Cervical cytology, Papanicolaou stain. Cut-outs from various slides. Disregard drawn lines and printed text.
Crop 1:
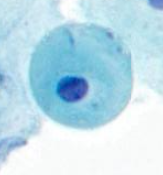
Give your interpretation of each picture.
The finding here is intermediate squamous cell(s).
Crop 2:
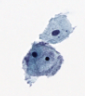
Gardnerella vaginalis. Category: organism.
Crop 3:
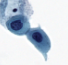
Seen here: atypical squamous cells, cannot exclude HSIL (ASC-H) (category: epithelial cell abnormality, squamous).